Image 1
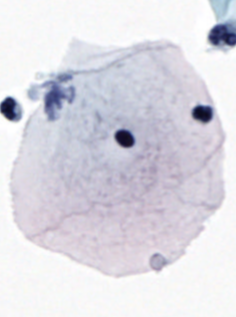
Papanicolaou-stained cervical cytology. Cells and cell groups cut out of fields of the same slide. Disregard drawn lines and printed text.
Finding: superficial squamous cell(s)
Category: normal cellular component
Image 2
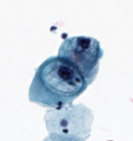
Finding: LSIL
Category: epithelial cell abnormality, squamous